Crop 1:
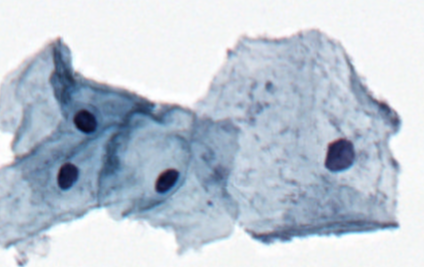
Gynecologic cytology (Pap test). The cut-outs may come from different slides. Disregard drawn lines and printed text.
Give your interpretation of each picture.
This shows superficial squamous cell(s).
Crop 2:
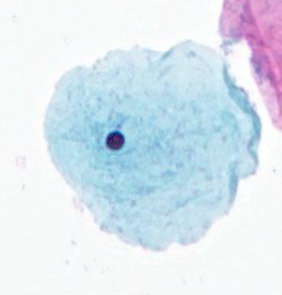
Superficial squamous cell(s).
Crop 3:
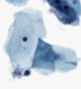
Seen here: superficial squamous cell(s) (category: normal cellular component).
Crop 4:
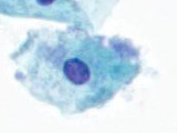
Read as Gardnerella vaginalis.